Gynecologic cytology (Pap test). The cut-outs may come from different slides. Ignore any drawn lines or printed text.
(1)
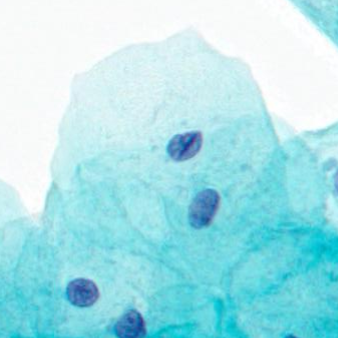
Intermediate squamous cell(s).
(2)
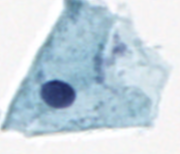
Intermediate squamous cell(s).
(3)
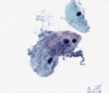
Shift in flora suggestive of bacterial vaginosis.
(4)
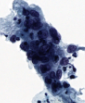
Seen here: HSIL (category: epithelial cell abnormality, squamous).
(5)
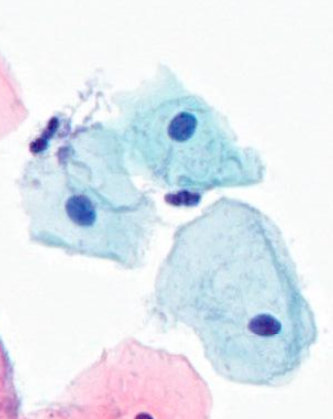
Intermediate squamous cell(s).
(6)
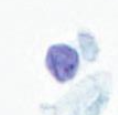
This shows lymphocyte(s).